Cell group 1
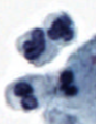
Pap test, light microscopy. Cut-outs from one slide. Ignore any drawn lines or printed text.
Finding: polymorphonuclear neutrophil(s)
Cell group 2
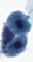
Finding: parabasal cell(s)
Category: normal cellular component
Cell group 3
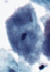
Finding: Gardnerella vaginalis (shift in flora suggestive of bacterial vaginosis)
Category: organism
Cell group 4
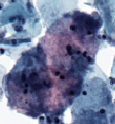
Finding: Gardnerella vaginalis (shift in flora suggestive of bacterial vaginosis)
Category: organism